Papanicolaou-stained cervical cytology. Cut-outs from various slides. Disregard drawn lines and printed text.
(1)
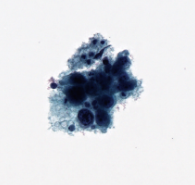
The finding here is atypical endocervical cells, favor neoplastic.
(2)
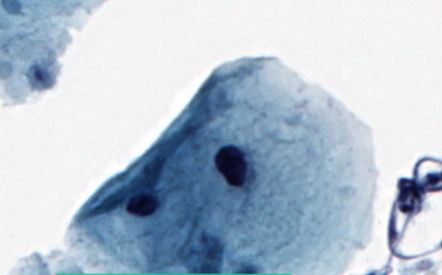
Intermediate squamous cell(s). Category: normal cellular component.
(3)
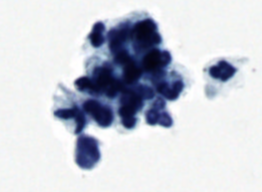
Neutrophil(s).
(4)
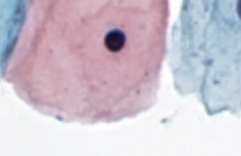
Superficial squamous cell(s). Category: normal cellular component.
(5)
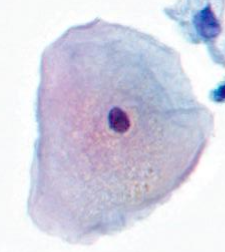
Read as superficial squamous cell(s).